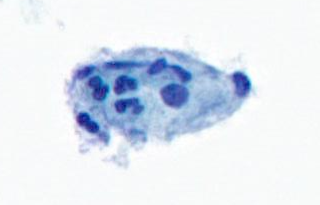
Cervical cytology, Papanicolaou stain.
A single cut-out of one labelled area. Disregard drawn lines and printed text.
Finding: Gardnerella vaginalis (shift in flora suggestive of bacterial vaginosis)
Category: organism